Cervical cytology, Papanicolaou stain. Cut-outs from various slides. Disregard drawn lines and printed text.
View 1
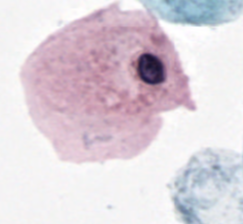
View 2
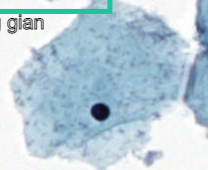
View 1: intermediate squamous cell(s)
View 2: superficial squamous cell(s)